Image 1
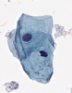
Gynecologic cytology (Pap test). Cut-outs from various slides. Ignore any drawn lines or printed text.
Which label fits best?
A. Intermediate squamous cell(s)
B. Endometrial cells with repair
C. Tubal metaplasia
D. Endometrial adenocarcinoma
A. Intermediate squamous cell(s)
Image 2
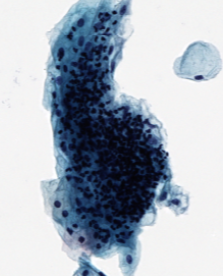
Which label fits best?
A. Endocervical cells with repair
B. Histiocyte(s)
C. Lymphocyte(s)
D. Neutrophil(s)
D. Neutrophil(s)